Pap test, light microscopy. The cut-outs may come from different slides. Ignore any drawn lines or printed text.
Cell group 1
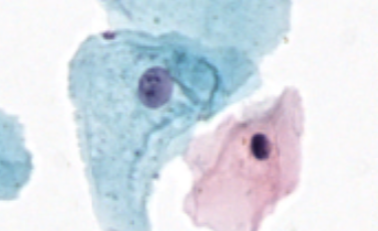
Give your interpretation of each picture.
This shows intermediate squamous cell(s).
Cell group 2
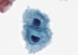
The finding here is squamous metaplasia.
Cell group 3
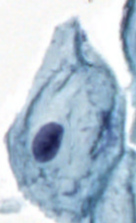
Read as intermediate squamous cell(s).
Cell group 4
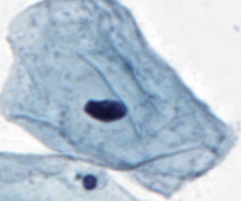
Superficial squamous cell(s). Category: normal cellular component.
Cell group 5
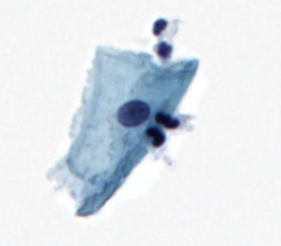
The finding here is intermediate squamous cell(s).
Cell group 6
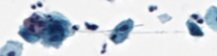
Read as Candida spp.